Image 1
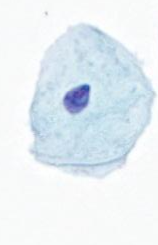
Papanicolaou-stained cervical cytology.
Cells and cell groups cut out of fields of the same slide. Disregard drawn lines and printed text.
Finding: intermediate squamous cell(s)
Category: normal cellular component
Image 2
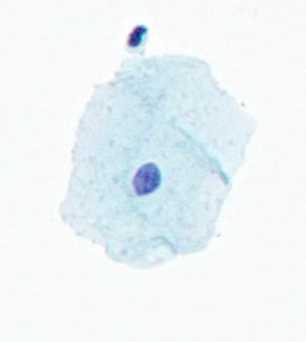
Finding: intermediate squamous cell(s)
Category: normal cellular component